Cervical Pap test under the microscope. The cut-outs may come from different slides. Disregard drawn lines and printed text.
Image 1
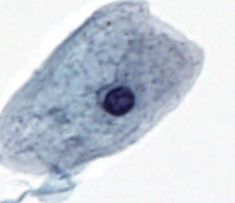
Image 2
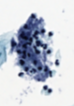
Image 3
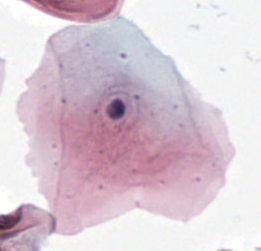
Image 1: intermediate squamous cell(s)
Image 2: polymorphonuclear neutrophil(s)
Image 3: superficial squamous cell(s)